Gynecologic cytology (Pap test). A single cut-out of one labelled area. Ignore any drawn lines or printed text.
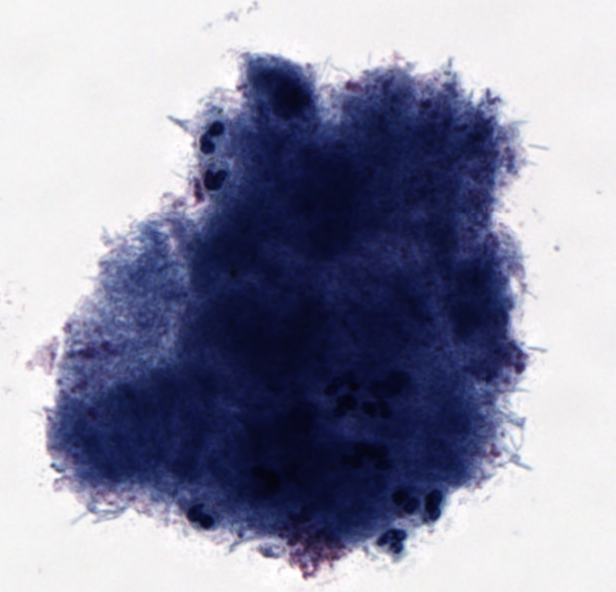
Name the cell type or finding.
The finding here is bacteria morphologically consistent with Actinomyces spp.